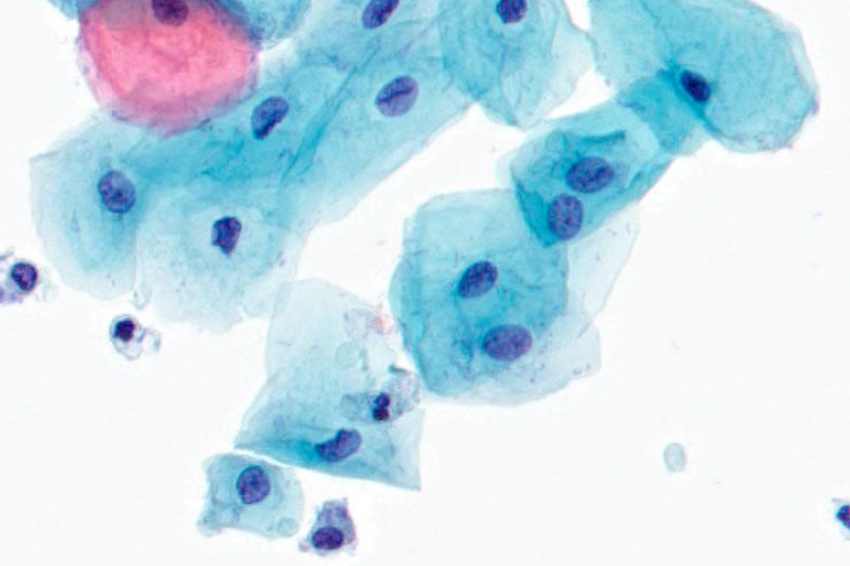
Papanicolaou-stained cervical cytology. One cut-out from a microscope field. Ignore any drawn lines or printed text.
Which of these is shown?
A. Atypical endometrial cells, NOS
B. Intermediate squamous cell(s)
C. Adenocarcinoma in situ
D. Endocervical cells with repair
B. Intermediate squamous cell(s)